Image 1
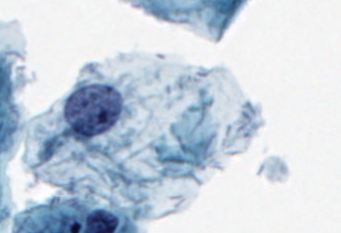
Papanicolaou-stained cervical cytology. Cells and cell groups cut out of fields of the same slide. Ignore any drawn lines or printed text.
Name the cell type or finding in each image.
Seen here: intermediate squamous cell(s) (category: normal cellular component).
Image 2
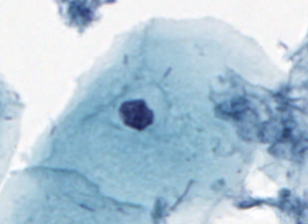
Read as intermediate squamous cell(s).
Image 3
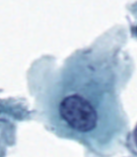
The finding here is squamous metaplasia.